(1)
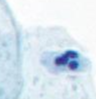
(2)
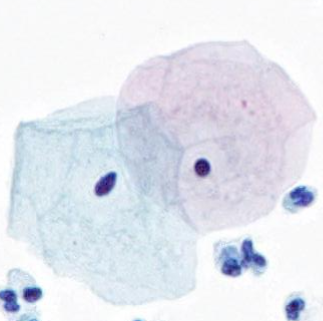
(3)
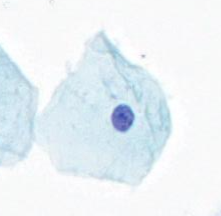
Papanicolaou-stained cervical cytology.
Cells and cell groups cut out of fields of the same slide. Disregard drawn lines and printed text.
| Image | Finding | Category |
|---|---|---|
| 1 | polymorphonuclear neutrophil(s) | - |
| 2 | superficial squamous cell(s) | normal cellular component |
| 3 | intermediate squamous cell(s) | normal cellular component |